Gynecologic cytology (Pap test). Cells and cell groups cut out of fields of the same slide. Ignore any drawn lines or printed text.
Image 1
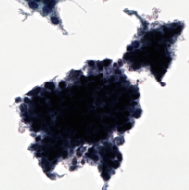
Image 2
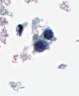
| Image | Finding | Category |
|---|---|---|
| 1 | HSIL | epithelial cell abnormality, squamous |
| 2 | HSIL | epithelial cell abnormality, squamous |